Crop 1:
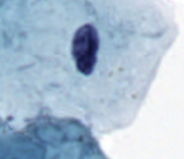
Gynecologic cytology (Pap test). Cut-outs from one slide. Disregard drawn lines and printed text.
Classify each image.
This shows superficial squamous cell(s).
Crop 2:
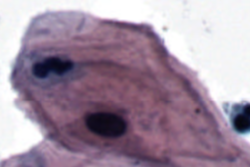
Interpretation: superficial squamous cell(s).
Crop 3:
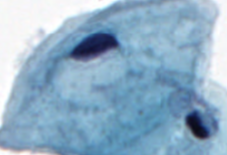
Seen here: superficial squamous cell(s) (category: normal cellular component).
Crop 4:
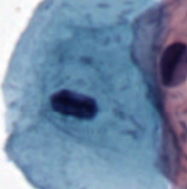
Seen here: superficial squamous cell(s) (category: normal cellular component).